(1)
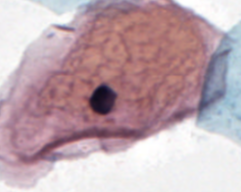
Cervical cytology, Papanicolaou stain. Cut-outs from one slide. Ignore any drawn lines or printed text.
Superficial squamous cell(s).
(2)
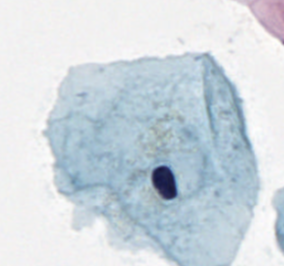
Read as intermediate squamous cell(s).
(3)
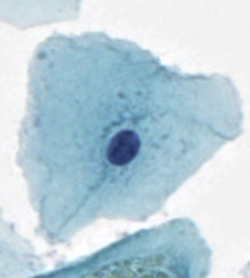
Read as intermediate squamous cell(s).
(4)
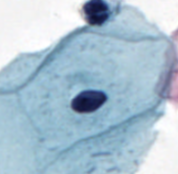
Read as superficial squamous cell(s).